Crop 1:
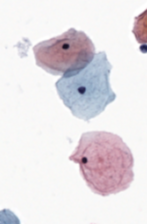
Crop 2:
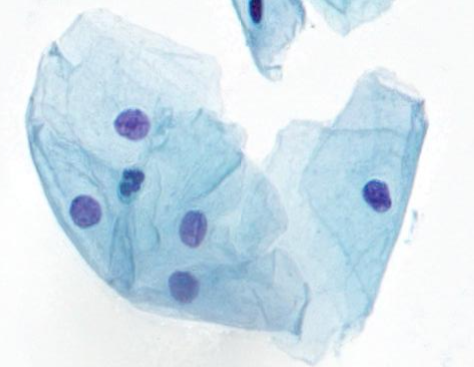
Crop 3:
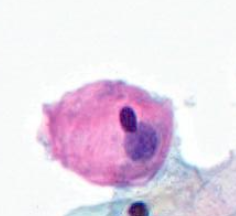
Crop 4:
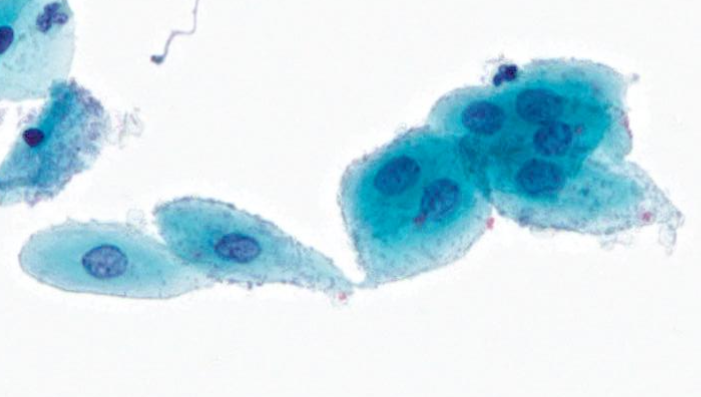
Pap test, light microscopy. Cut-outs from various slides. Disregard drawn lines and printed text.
Crop 1: superficial squamous cell(s)
Crop 2: intermediate squamous cell(s)
Crop 3: superficial squamous cell(s)
Crop 4: squamous metaplasia